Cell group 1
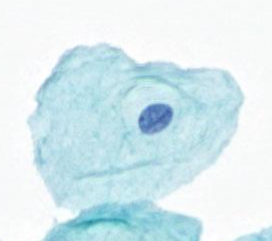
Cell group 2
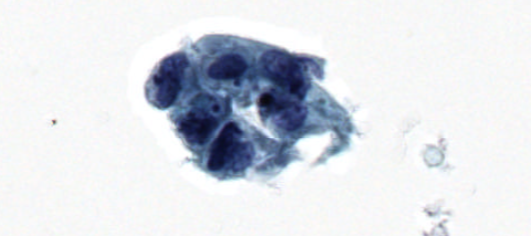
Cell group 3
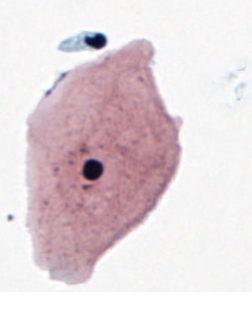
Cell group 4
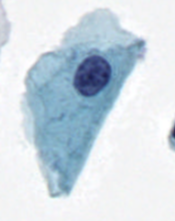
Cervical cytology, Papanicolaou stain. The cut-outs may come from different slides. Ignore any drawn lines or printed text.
Cell group 1: intermediate squamous cell(s)
Cell group 2: atypical glandular cells, favor neoplastic (AGC-FN)
Cell group 3: superficial squamous cell(s)
Cell group 4: intermediate squamous cell(s)